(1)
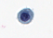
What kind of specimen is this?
Gynecologic cytology (Pap test).
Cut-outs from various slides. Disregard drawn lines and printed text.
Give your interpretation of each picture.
The finding here is basal cell(s).
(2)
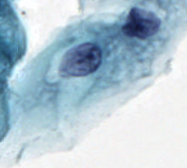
This shows intermediate squamous cell(s).
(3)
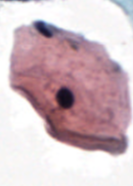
Read as superficial squamous cell(s).
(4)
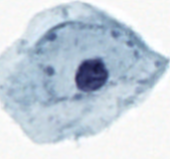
The finding here is intermediate squamous cell(s).
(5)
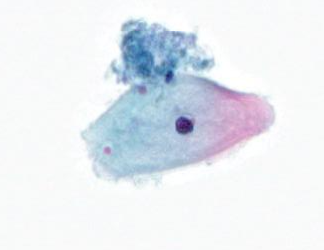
This shows superficial squamous cell(s).